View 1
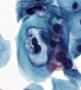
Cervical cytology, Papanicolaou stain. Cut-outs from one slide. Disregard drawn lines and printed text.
This shows low-grade squamous intraepithelial lesion (LSIL).
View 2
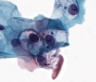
Interpretation: low-grade squamous intraepithelial lesion (LSIL).
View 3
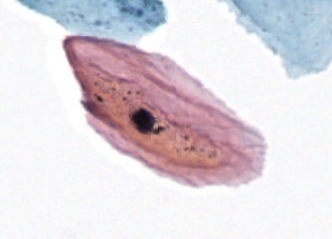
Superficial squamous cell(s). Category: normal cellular component.